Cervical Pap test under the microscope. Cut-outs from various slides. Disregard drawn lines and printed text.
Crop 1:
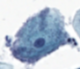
Finding: shift in flora suggestive of bacterial vaginosis
Category: organism
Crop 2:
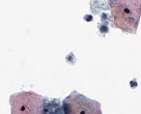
Finding: Trichomonas vaginalis
Category: organism